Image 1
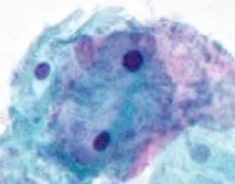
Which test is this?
Cervical Pap test under the microscope.
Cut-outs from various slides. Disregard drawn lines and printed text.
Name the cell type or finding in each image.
Shift in flora suggestive of bacterial vaginosis.
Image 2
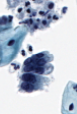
The finding here is endocervical glandular cell(s).
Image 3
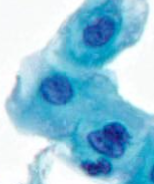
This shows squamous metaplasia.
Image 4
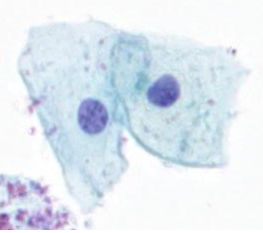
Intermediate squamous cell(s).
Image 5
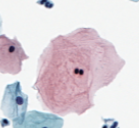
The finding here is superficial squamous cell(s).
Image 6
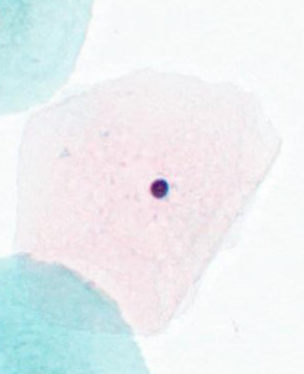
Seen here: superficial squamous cell(s) (category: normal cellular component).
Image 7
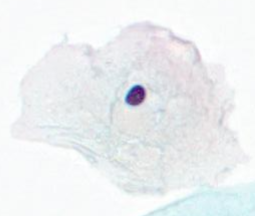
The finding here is superficial squamous cell(s).
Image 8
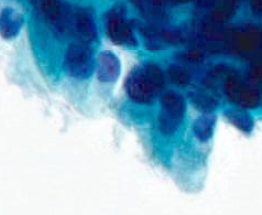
Squamous metaplasia. Category: non-neoplastic finding.